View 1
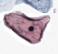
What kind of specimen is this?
Pap test, light microscopy.
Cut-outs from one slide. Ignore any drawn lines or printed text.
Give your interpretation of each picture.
Seen here: superficial squamous cell(s) (category: normal cellular component).
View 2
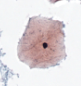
Interpretation: superficial squamous cell(s).
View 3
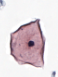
Superficial squamous cell(s).
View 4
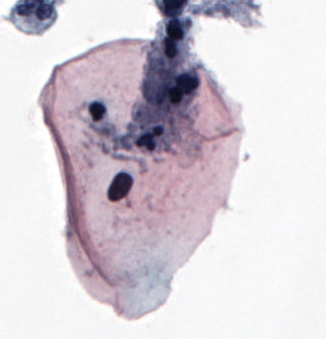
Interpretation: superficial squamous cell(s).
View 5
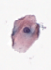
Superficial squamous cell(s).
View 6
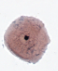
Superficial squamous cell(s).
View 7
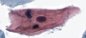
This shows superficial squamous cell(s).